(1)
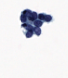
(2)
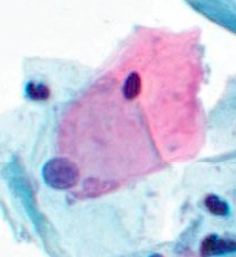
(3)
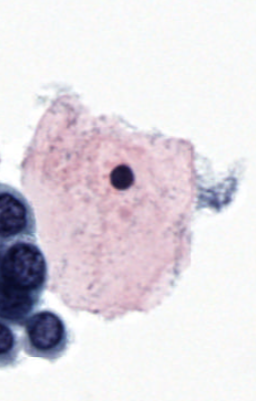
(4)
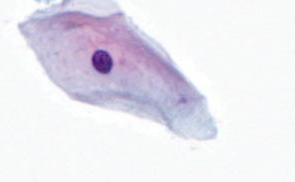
Pap test, light microscopy.
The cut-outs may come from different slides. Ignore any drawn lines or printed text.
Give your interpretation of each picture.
Image 1: atypical squamous cells, cannot exclude HSIL (ASC-H)
Image 2: superficial squamous cell(s)
Image 3: superficial squamous cell(s)
Image 4: superficial squamous cell(s)